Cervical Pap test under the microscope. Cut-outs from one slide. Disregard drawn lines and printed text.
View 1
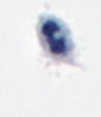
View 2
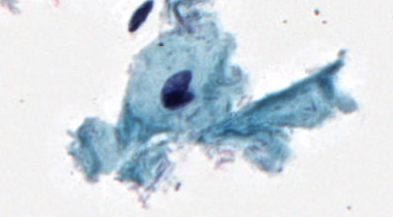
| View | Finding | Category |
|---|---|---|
| 1 | neutrophil(s) | - |
| 2 | intermediate squamous cell(s) | normal cellular component |